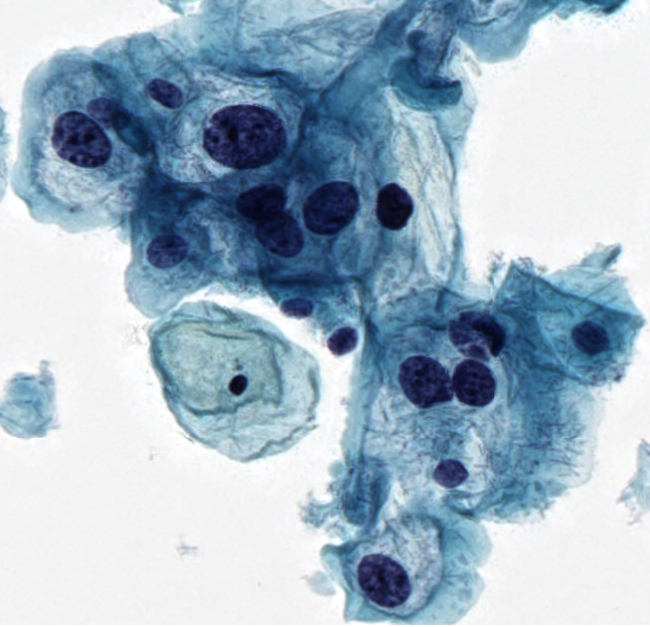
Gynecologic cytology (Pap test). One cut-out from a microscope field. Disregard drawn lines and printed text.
{"finding": "LSIL", "category": "epithelial cell abnormality, squamous"}